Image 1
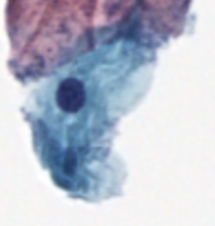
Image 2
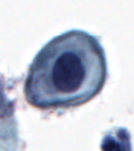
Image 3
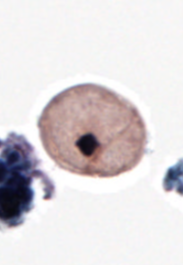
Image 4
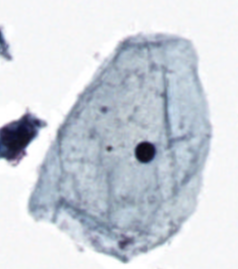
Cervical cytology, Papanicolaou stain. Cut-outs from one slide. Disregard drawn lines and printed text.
{"image_1": "intermediate squamous cell(s)", "image_2": "LSIL", "image_3": "superficial squamous cell(s)", "image_4": "superficial squamous cell(s)"}